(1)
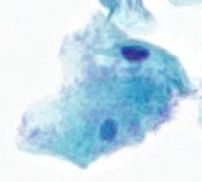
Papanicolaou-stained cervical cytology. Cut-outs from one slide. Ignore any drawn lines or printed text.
Read as Gardnerella vaginalis.
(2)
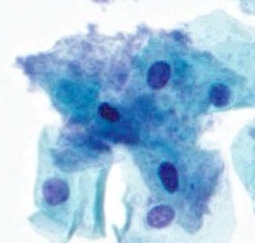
Gardnerella vaginalis. Category: organism.
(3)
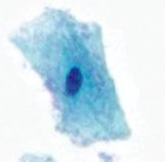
This shows superficial squamous cell(s).